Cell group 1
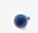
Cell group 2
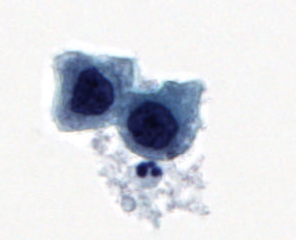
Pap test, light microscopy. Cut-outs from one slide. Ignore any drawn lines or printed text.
Cell group 1: basal cell(s)
Cell group 2: high-grade squamous intraepithelial lesion (HSIL)